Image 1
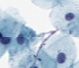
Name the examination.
Cervical cytology, Papanicolaou stain.
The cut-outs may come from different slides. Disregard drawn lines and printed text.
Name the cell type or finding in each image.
This shows Candida spp.
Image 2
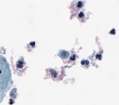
The finding here is Trichomonas vaginalis.
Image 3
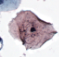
The finding here is superficial squamous cell(s).